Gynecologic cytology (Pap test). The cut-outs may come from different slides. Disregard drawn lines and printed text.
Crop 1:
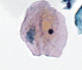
{"finding": "superficial squamous cell(s)", "category": "normal cellular component"}
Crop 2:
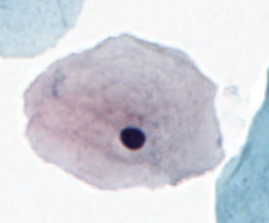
{"finding": "superficial squamous cell(s)", "category": "normal cellular component"}
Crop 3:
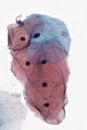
{"finding": "superficial squamous cell(s)", "category": "normal cellular component"}
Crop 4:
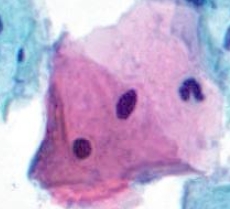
{"finding": "superficial squamous cell(s)", "category": "normal cellular component"}
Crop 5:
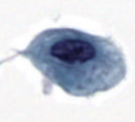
{"finding": "parabasal cell(s)", "category": "normal cellular component"}
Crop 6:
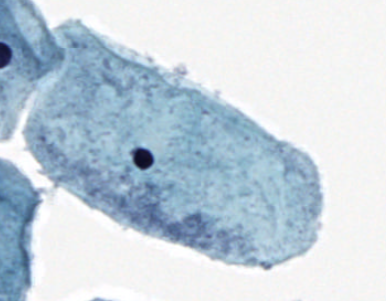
{"finding": "superficial squamous cell(s)", "category": "normal cellular component"}